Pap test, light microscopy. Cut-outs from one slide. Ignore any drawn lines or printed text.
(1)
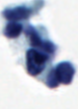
Read as polymorphonuclear neutrophil(s).
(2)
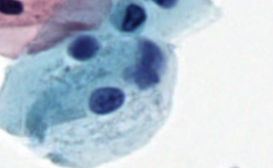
Intermediate squamous cell(s).
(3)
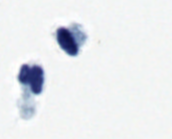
Polymorphonuclear neutrophil(s).
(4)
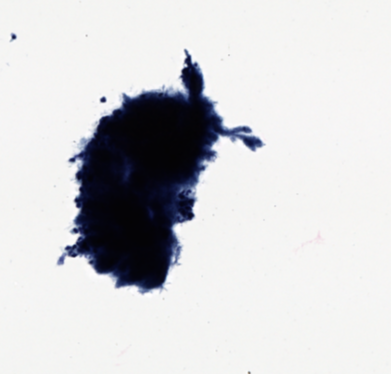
This shows bacteria morphologically consistent with Actinomyces spp.
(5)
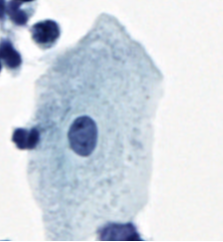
The finding here is intermediate squamous cell(s).
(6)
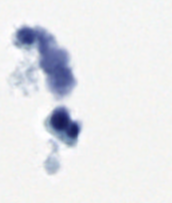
The finding here is polymorphonuclear neutrophil(s).